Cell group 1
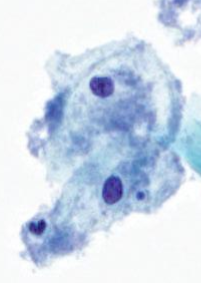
Cervical Pap test under the microscope.
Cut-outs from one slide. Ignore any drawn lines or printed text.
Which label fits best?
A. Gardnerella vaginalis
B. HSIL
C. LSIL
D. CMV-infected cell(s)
A. Gardnerella vaginalis
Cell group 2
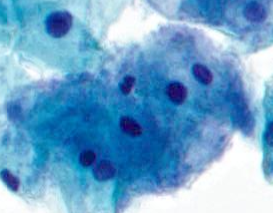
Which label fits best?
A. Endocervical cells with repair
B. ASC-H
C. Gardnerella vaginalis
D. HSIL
C. Gardnerella vaginalis